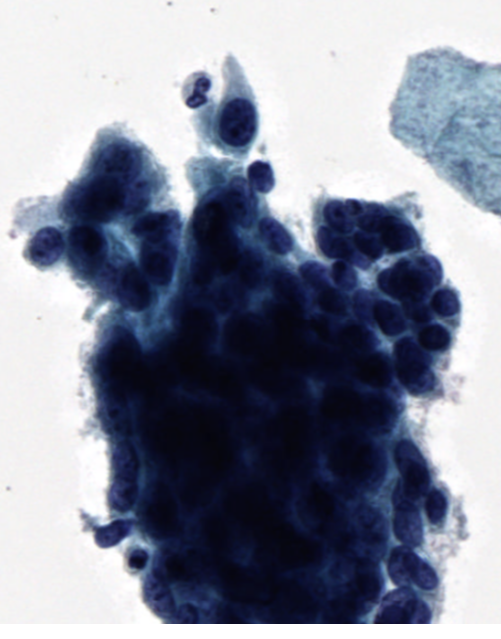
Papanicolaou-stained cervical cytology.
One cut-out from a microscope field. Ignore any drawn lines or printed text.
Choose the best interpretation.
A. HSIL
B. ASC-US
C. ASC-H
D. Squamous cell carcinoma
C. ASC-H